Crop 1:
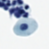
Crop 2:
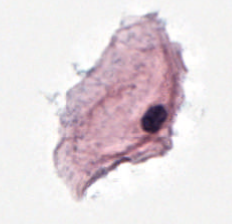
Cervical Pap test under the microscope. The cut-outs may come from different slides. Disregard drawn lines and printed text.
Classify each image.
Crop 1: parabasal cell(s)
Crop 2: superficial squamous cell(s)